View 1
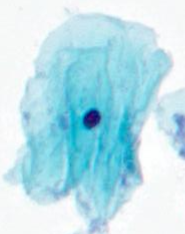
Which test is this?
Papanicolaou-stained cervical cytology.
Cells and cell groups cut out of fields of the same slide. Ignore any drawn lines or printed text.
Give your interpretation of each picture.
Read as superficial squamous cell(s).
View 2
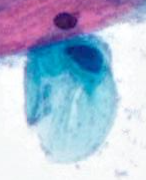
Intermediate squamous cell(s).
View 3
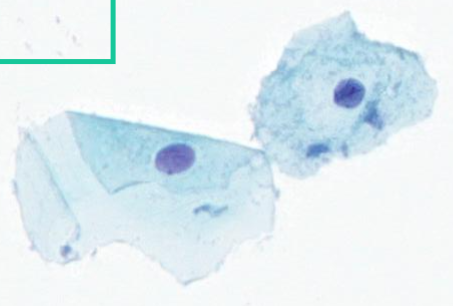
Intermediate squamous cell(s).
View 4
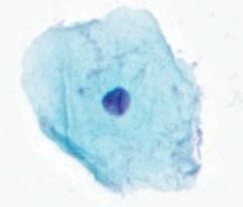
Intermediate squamous cell(s).
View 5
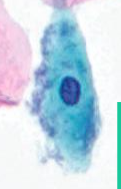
Read as intermediate squamous cell(s).